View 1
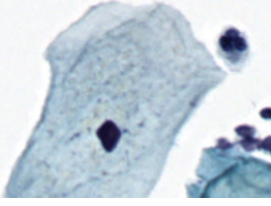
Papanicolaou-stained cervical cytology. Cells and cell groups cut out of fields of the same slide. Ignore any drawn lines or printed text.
{"finding": "superficial squamous cell(s)", "category": "normal cellular component"}
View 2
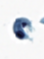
{"finding": "squamous metaplasia", "category": "non-neoplastic finding"}
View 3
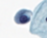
{"finding": "squamous metaplasia", "category": "non-neoplastic finding"}
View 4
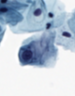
{"finding": "ASC-US", "category": "epithelial cell abnormality, squamous"}
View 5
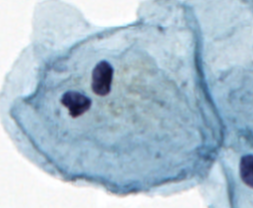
{"finding": "superficial squamous cell(s)", "category": "normal cellular component"}